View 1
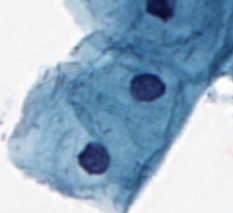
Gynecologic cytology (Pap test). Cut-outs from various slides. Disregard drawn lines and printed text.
Intermediate squamous cell(s). Category: normal cellular component.
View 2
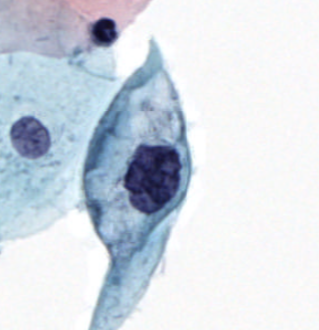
Interpretation: low-grade squamous intraepithelial lesion (LSIL).
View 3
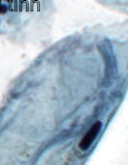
This shows superficial squamous cell(s).
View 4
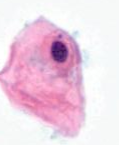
Superficial squamous cell(s). Category: normal cellular component.
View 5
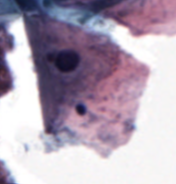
Interpretation: superficial squamous cell(s).
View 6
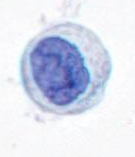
The finding here is HSIL.